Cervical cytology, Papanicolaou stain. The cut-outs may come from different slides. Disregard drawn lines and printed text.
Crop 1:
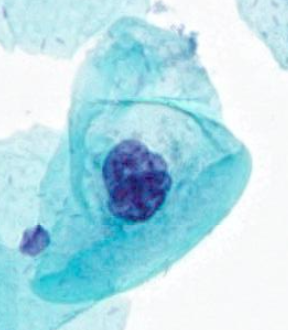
The finding here is LSIL.
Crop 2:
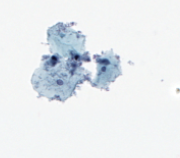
Gardnerella vaginalis (shift in flora suggestive of bacterial vaginosis). Category: organism.
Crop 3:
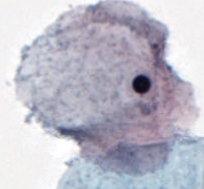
Seen here: superficial squamous cell(s) (category: normal cellular component).
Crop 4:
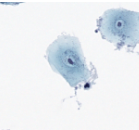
This shows squamous cell(s) with a perinuclear halo.
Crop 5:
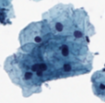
This shows intermediate squamous cell(s).
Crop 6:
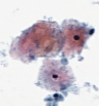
Read as Gardnerella vaginalis (shift in flora suggestive of bacterial vaginosis).
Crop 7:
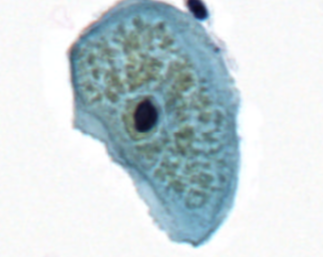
The finding here is superficial squamous cell(s).
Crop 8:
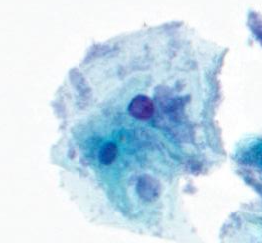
Gardnerella vaginalis (shift in flora suggestive of bacterial vaginosis). Category: organism.